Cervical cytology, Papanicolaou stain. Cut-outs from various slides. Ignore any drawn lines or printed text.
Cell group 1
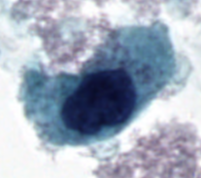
This shows high-grade squamous intraepithelial lesion (HSIL).
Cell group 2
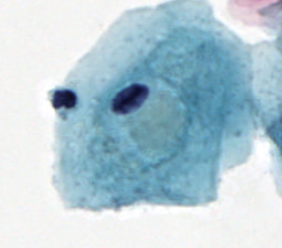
Intermediate squamous cell(s).
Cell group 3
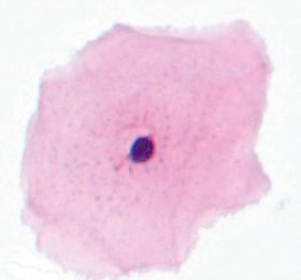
Seen here: superficial squamous cell(s) (category: normal cellular component).
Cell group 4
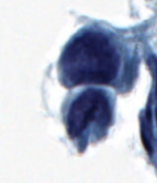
This shows ASC-H.
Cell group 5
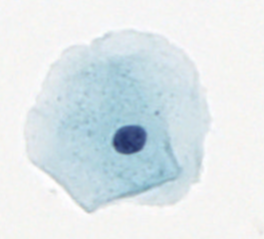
Interpretation: intermediate squamous cell(s).
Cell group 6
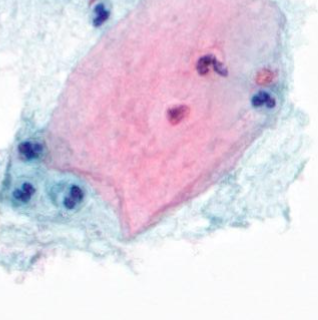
Seen here: superficial squamous cell(s) (category: normal cellular component).